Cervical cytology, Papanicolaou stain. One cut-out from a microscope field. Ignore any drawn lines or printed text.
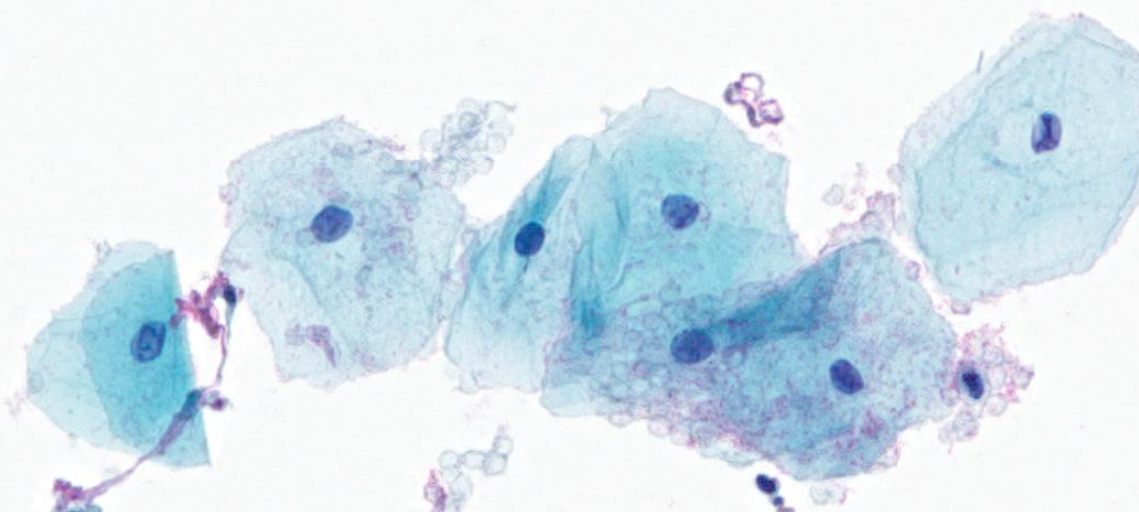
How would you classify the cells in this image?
The finding here is intermediate squamous cell(s).